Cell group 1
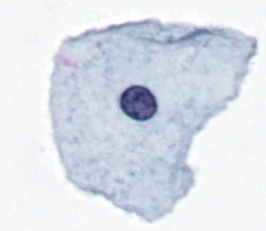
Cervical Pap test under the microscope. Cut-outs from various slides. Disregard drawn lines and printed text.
Interpretation: intermediate squamous cell(s).
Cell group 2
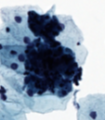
Interpretation: polymorphonuclear neutrophil(s).
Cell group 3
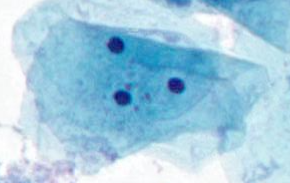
Seen here: intermediate squamous cell(s) (category: normal cellular component).
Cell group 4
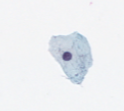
The finding here is intermediate squamous cell(s).
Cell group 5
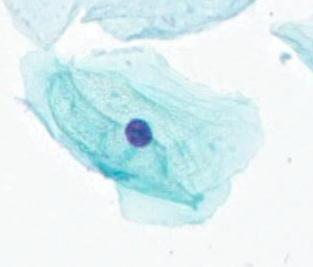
Interpretation: superficial squamous cell(s).
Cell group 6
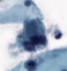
Read as endocervical cell(s).
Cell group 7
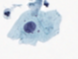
Low-grade squamous intraepithelial lesion (LSIL). Category: epithelial cell abnormality, squamous.
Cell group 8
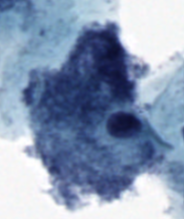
Gardnerella vaginalis.